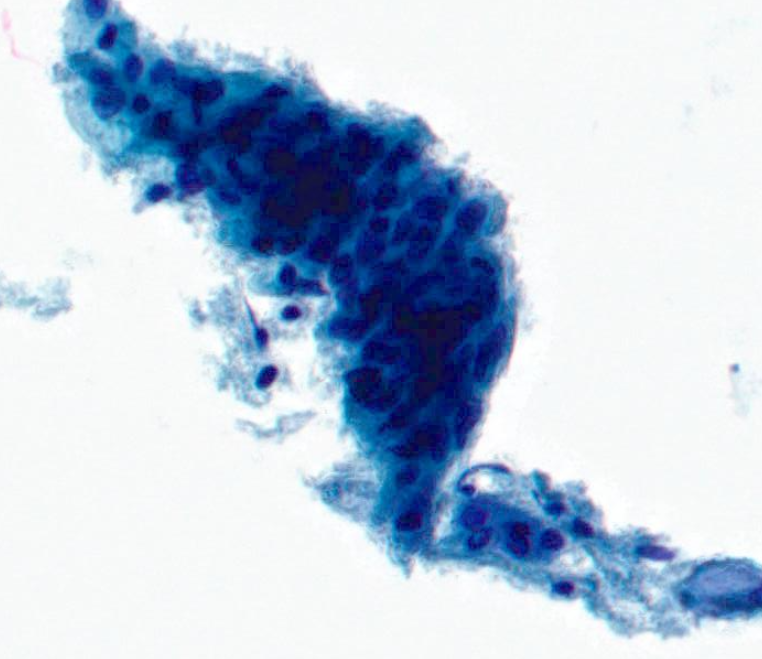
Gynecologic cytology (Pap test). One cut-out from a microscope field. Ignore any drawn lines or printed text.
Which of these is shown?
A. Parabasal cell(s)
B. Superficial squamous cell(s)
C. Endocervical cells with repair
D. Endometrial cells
A. Parabasal cell(s)